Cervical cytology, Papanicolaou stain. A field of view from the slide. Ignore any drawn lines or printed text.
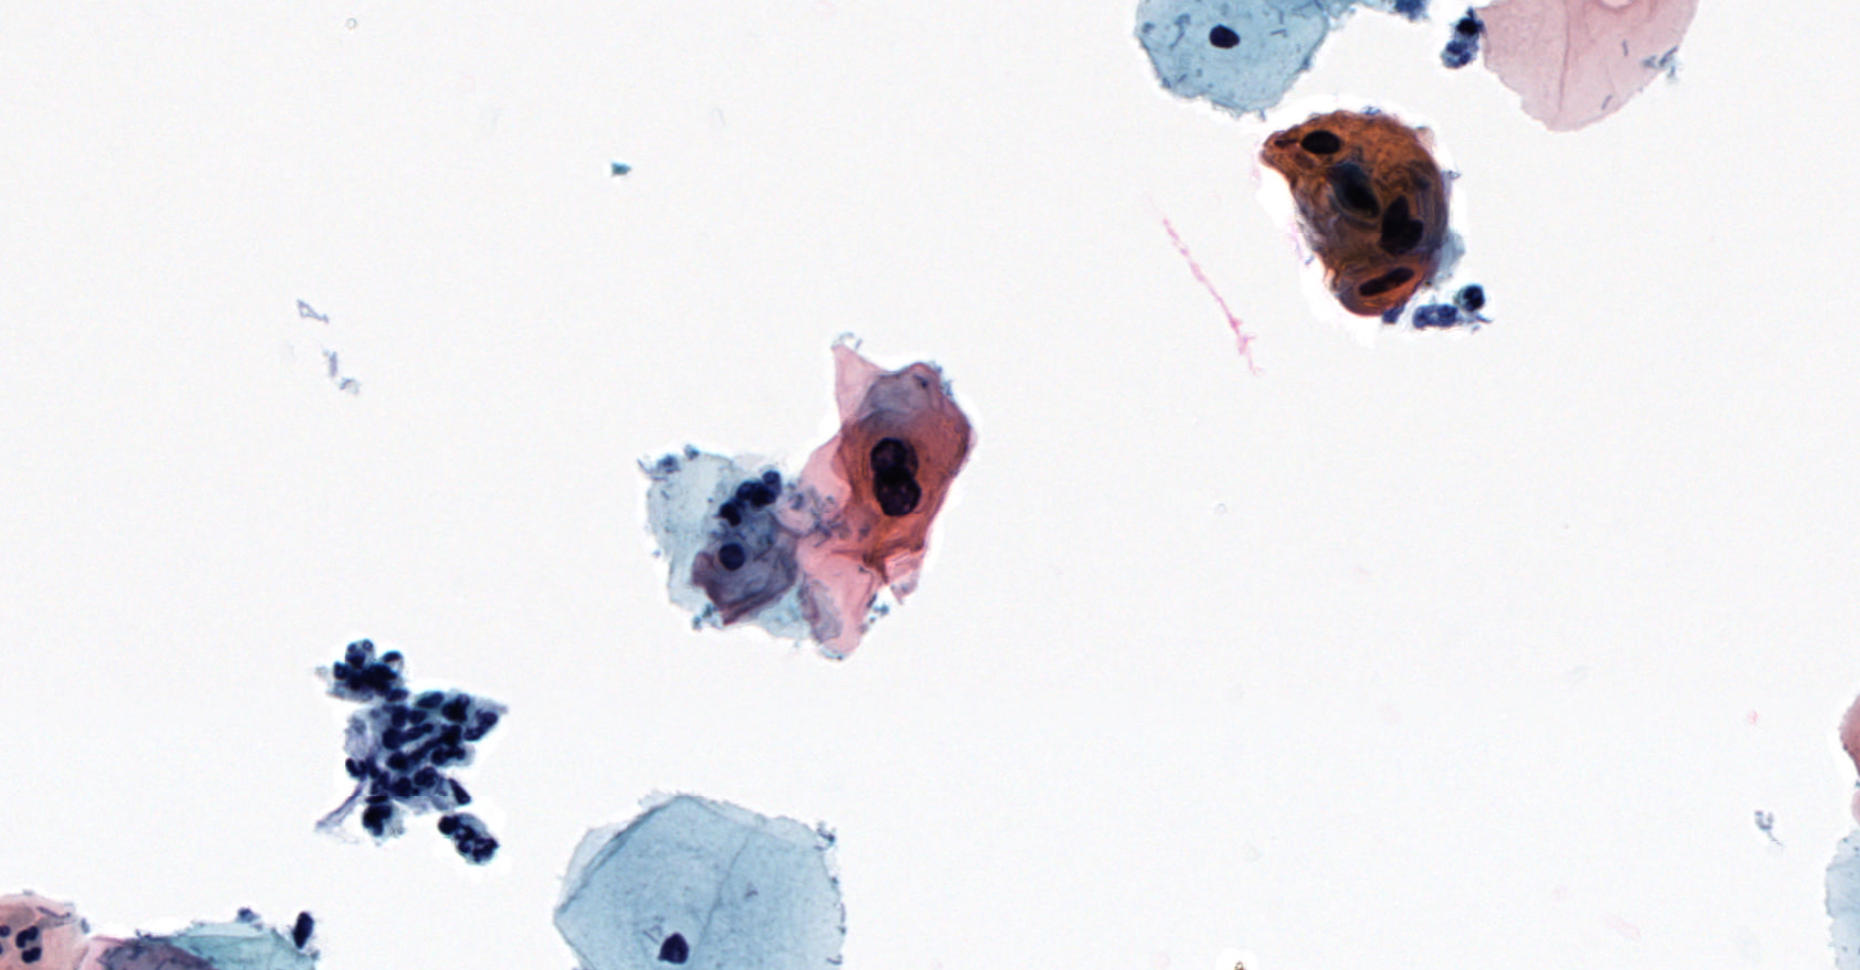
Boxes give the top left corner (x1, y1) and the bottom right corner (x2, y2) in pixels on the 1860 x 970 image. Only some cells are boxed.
Low-grade squamous intraepithelial lesion (LSIL) at x1=760, y1=322, x2=999, y2=681
Low-grade squamous intraepithelial lesion (LSIL) at x1=1233, y1=64, x2=1499, y2=370